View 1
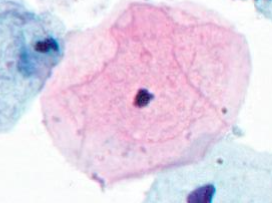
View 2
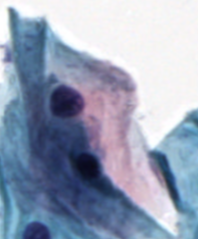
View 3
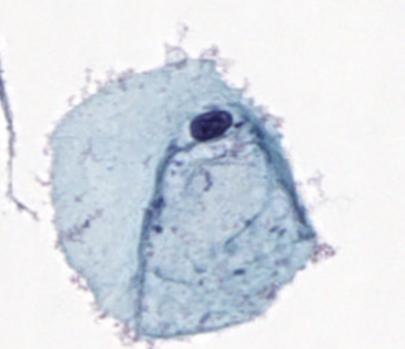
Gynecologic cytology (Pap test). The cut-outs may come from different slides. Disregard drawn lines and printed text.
{"view_1": "superficial squamous cell(s)", "view_2": "superficial squamous cell(s)", "view_3": "intermediate squamous cell(s)"}